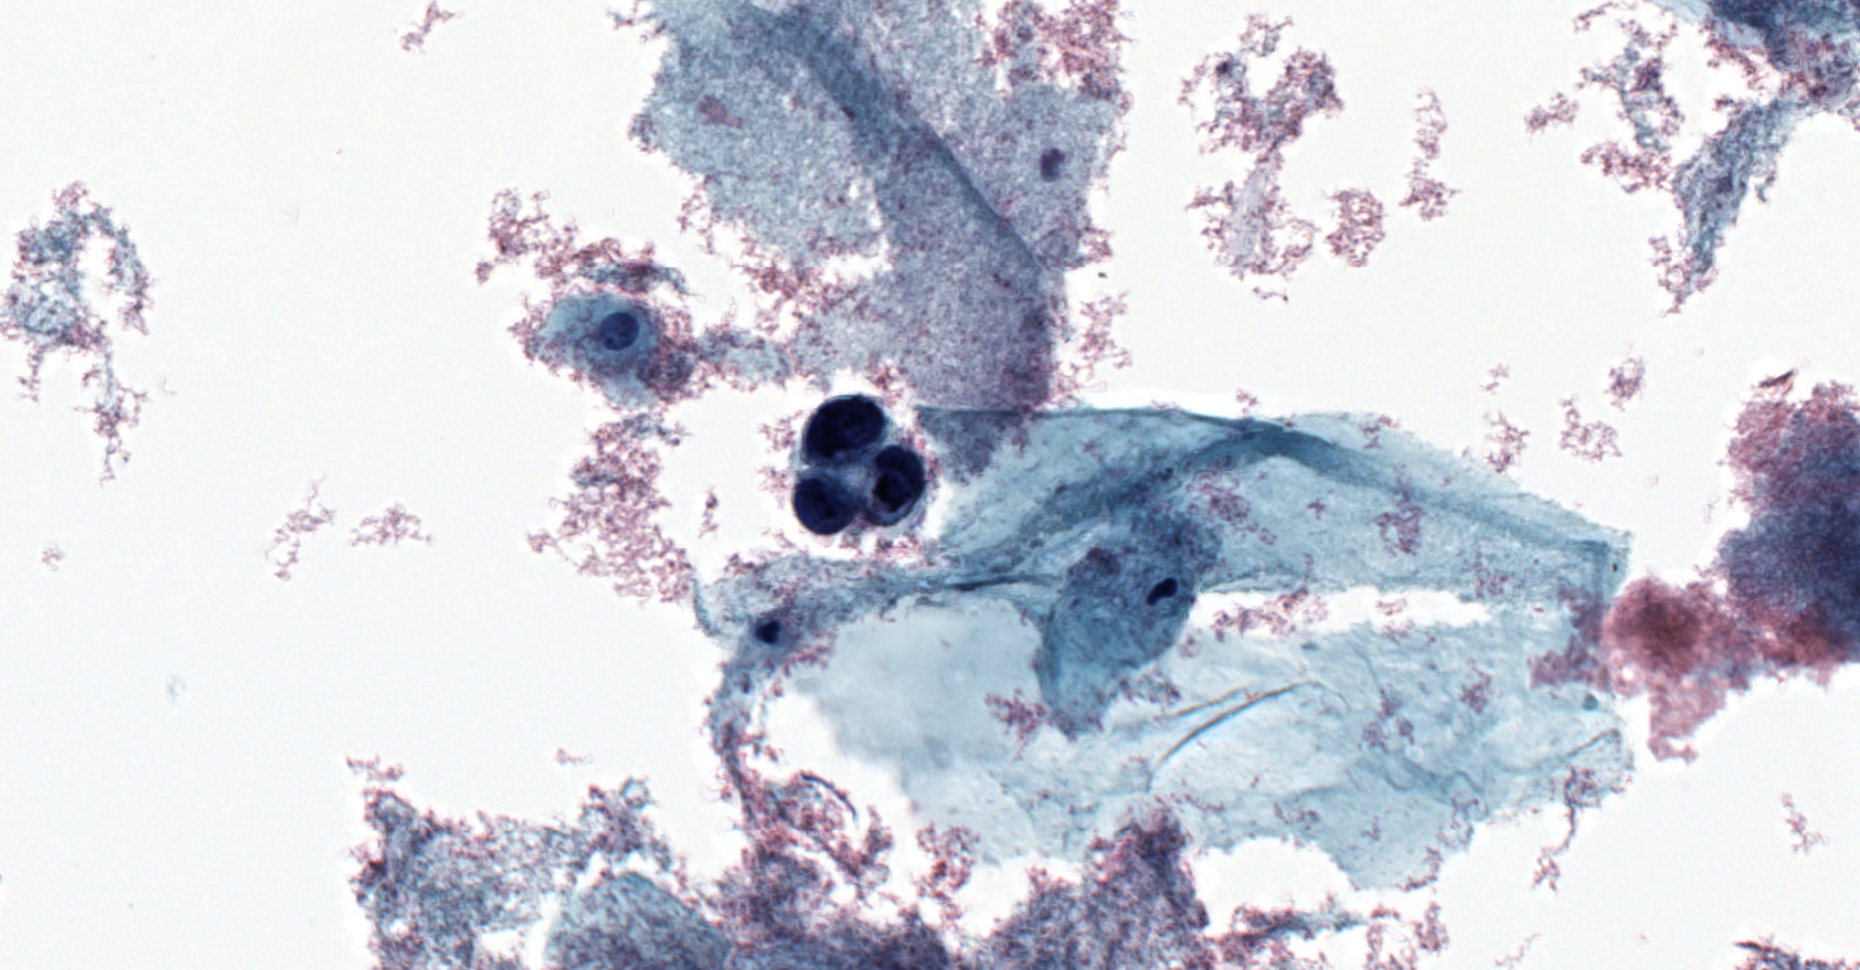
Pap test, light microscopy.
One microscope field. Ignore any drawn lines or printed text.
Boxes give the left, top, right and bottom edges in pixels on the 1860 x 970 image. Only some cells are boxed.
Intermediate squamous cell(s) at left=472, top=219, right=699, bottom=445
Endocervical adenocarcinoma at left=754, top=344, right=1021, bottom=584